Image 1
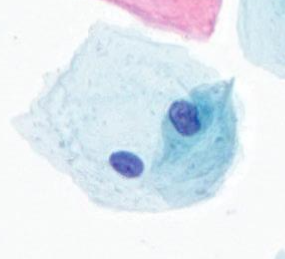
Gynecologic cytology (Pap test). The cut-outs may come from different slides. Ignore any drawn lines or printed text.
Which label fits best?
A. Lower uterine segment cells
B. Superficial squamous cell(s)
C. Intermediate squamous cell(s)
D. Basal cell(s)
C. Intermediate squamous cell(s)
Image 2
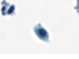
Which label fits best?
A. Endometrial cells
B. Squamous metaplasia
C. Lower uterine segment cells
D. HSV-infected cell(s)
B. Squamous metaplasia
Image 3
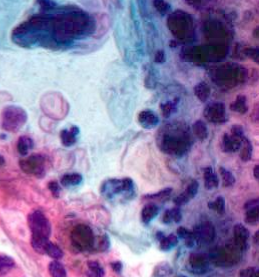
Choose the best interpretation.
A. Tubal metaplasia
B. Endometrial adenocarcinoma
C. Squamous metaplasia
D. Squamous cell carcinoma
D. Squamous cell carcinoma